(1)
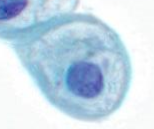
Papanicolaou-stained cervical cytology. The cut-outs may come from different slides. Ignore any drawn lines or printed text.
Interpretation: squamous cell(s) with a perinuclear halo.
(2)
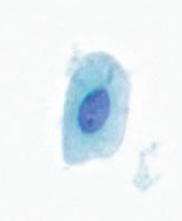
Read as parabasal cell(s).